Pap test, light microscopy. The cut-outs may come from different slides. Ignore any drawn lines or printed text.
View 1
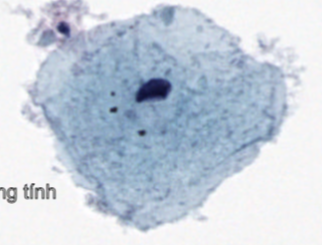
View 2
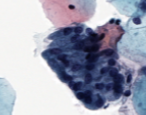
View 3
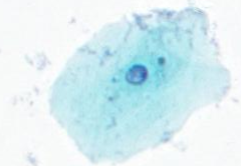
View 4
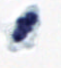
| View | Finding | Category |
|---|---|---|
| 1 | superficial squamous cell(s) | normal cellular component |
| 2 | endocervical cell(s) | normal cellular component |
| 3 | intermediate squamous cell(s) | normal cellular component |
| 4 | neutrophil(s) | - |